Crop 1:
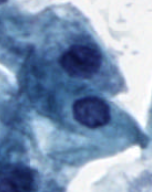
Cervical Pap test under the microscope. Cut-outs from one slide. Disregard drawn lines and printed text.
Finding: intermediate squamous cell(s)
Category: normal cellular component
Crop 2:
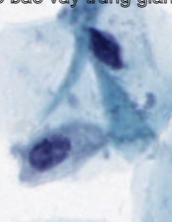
Finding: intermediate squamous cell(s)
Category: normal cellular component
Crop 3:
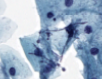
Finding: Candida spp.
Category: organism
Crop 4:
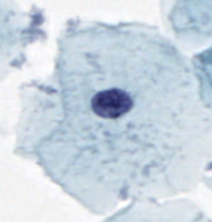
Finding: intermediate squamous cell(s)
Category: normal cellular component
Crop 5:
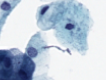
Finding: Candida spp.
Category: organism
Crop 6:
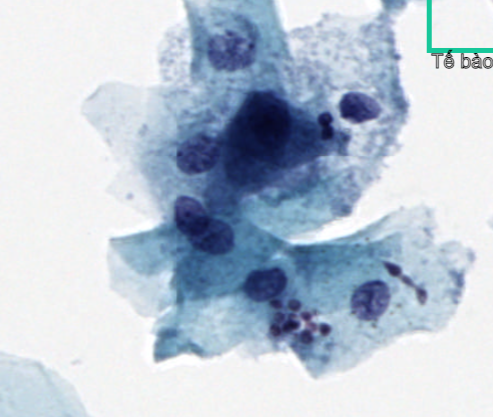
Finding: Candida spp.
Category: organism